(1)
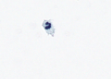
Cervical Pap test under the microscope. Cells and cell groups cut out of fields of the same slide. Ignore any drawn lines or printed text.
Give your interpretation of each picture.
This shows polymorphonuclear neutrophil(s).
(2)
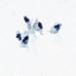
Interpretation: polymorphonuclear neutrophil(s).
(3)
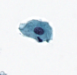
Read as squamous metaplasia.
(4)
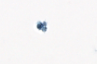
Polymorphonuclear neutrophil(s).
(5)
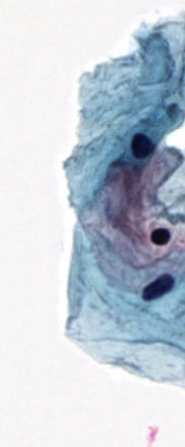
This shows intermediate squamous cell(s).
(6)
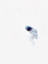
The finding here is polymorphonuclear neutrophil(s).